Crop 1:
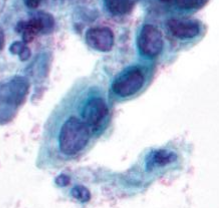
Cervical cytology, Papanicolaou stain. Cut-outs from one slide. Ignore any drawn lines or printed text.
This shows cell(s) infected with herpes simplex virus (HSV).
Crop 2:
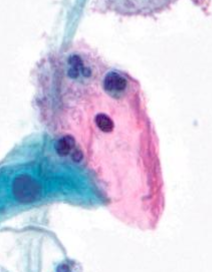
This shows superficial squamous cell(s).
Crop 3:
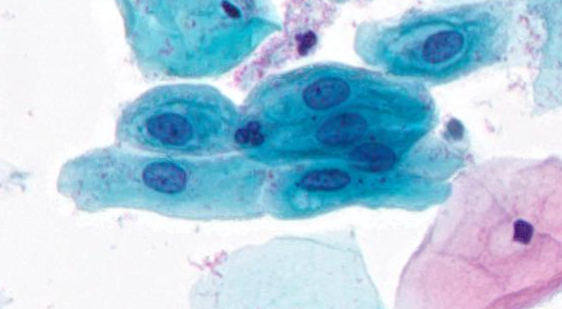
Seen here: squamous metaplasia (category: non-neoplastic finding).
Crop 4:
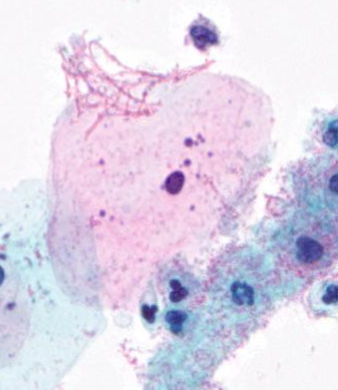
Read as superficial squamous cell(s).